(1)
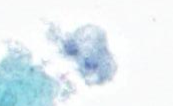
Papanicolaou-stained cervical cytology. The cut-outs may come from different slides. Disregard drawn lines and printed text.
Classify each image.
The finding here is Trichomonas vaginalis.
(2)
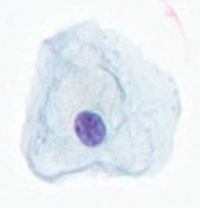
Seen here: intermediate squamous cell(s) (category: normal cellular component).
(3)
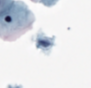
The finding here is Trichomonas vaginalis.
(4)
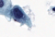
LSIL.
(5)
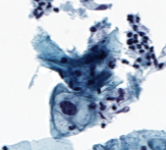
LSIL.